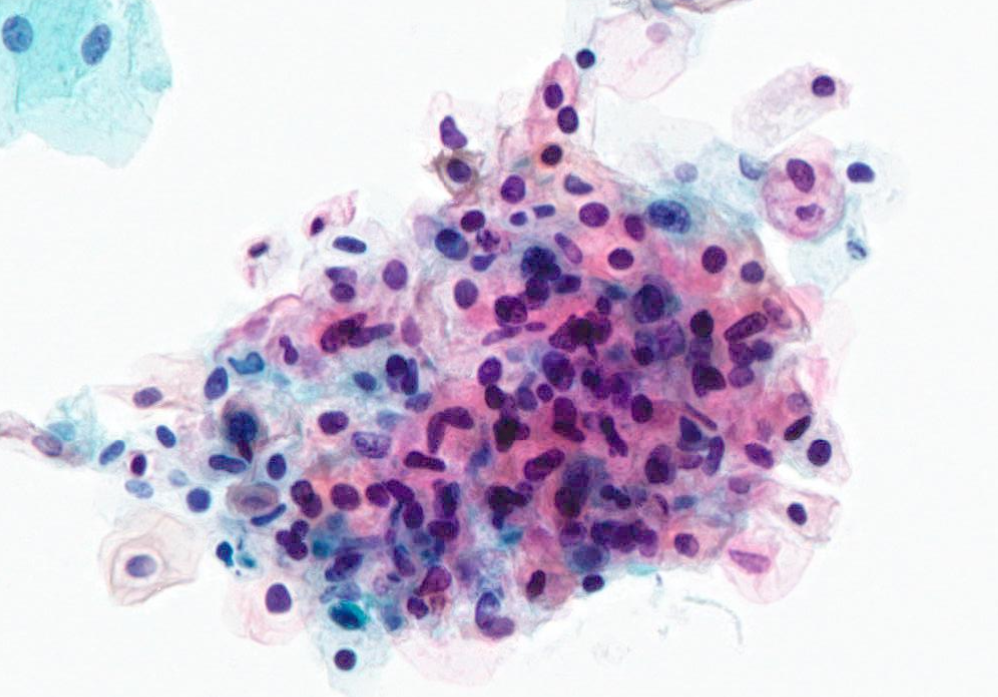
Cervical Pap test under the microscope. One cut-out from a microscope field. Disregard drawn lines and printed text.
HSIL.